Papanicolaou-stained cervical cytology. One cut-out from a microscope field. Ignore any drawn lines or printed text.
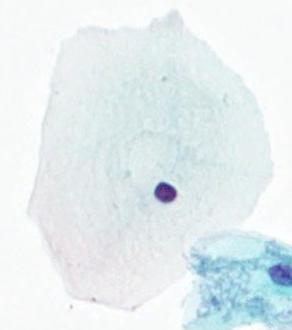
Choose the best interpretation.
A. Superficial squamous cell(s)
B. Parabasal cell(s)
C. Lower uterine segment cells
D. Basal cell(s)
A. Superficial squamous cell(s)